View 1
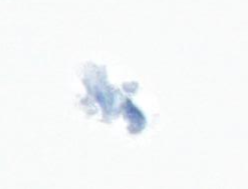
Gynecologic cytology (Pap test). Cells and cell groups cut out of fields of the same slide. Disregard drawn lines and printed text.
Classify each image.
Read as Trichomonas vaginalis.
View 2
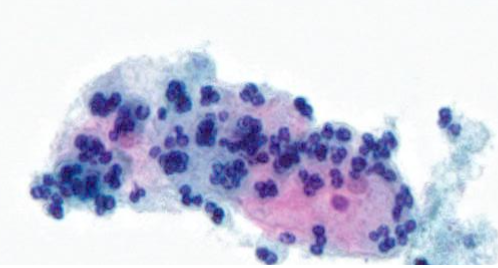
Interpretation: polymorphonuclear neutrophil(s).
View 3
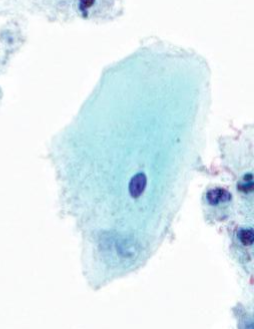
This shows superficial squamous cell(s).
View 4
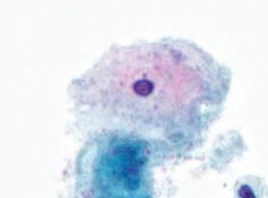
Read as Trichomonas vaginalis.
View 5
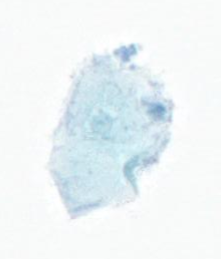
Superficial squamous cell(s). Category: normal cellular component.